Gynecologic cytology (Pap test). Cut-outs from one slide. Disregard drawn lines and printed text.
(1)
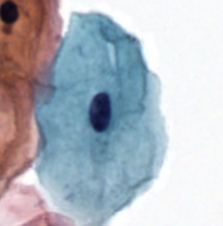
This shows intermediate squamous cell(s).
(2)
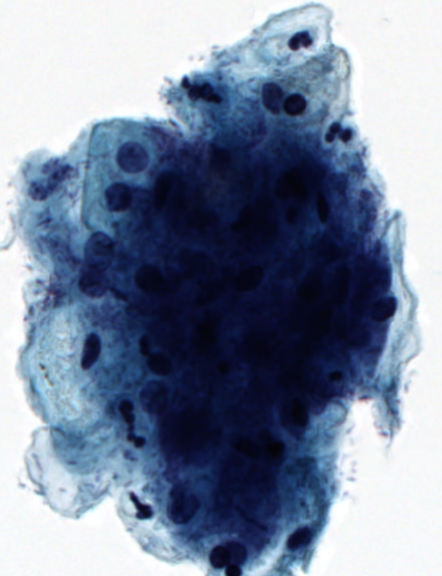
Read as intermediate squamous cell(s).
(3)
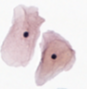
Interpretation: superficial squamous cell(s).
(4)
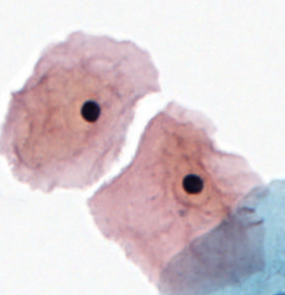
Superficial squamous cell(s).
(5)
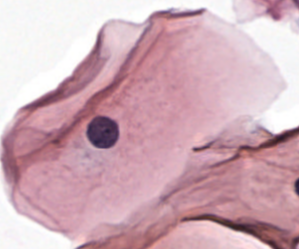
Intermediate squamous cell(s). Category: normal cellular component.